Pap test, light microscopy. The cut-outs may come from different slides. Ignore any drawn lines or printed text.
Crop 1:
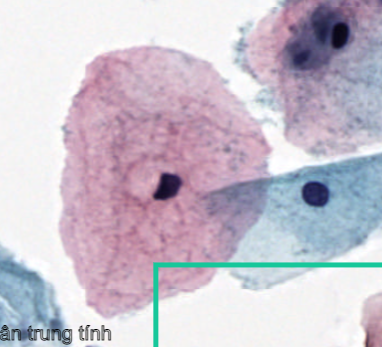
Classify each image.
The finding here is Gardnerella vaginalis.
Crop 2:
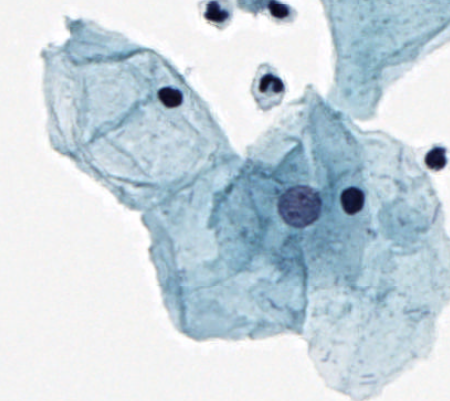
This shows intermediate squamous cell(s).
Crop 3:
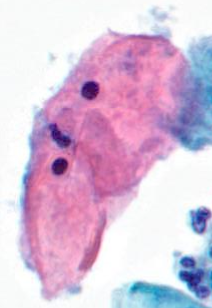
This shows superficial squamous cell(s).
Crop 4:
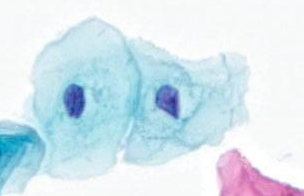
Read as intermediate squamous cell(s).
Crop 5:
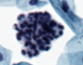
Neutrophil(s).
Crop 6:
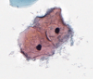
Read as superficial squamous cell(s).
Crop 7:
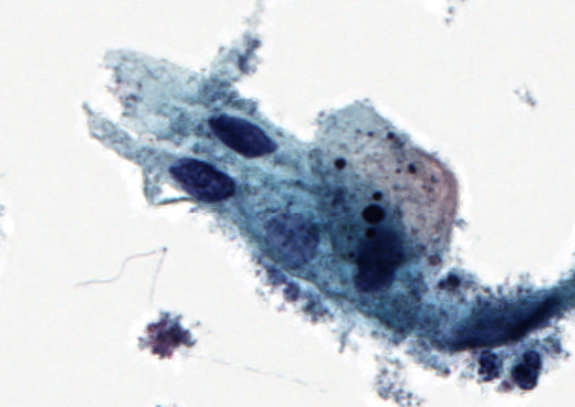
Seen here: high-grade squamous intraepithelial lesion (HSIL) (category: epithelial cell abnormality, squamous).
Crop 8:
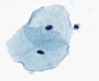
Seen here: superficial squamous cell(s) (category: normal cellular component).